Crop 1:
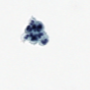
Gynecologic cytology (Pap test).
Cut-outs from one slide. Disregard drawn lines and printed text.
Finding: neutrophil(s)
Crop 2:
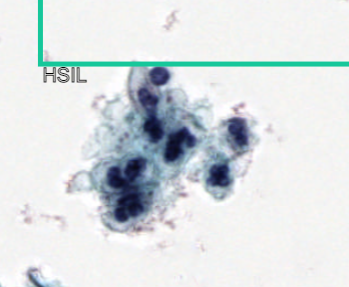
Finding: neutrophil(s)
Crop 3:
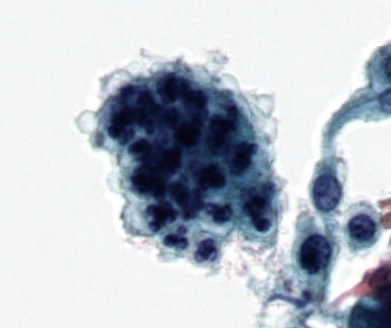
Finding: neutrophil(s)
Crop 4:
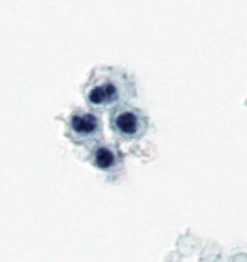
Finding: neutrophil(s)